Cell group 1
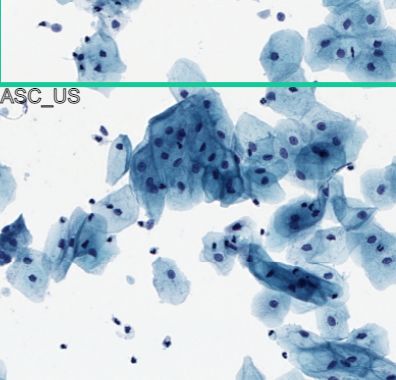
Papanicolaou-stained cervical cytology.
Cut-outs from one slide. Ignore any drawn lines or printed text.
The finding here is intermediate squamous cell(s).
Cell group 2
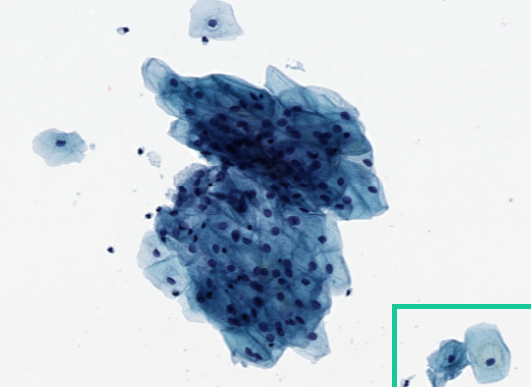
The finding here is ASC-US.
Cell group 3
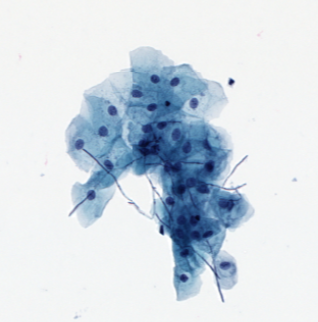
Read as Candida spp.
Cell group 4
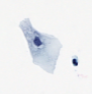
Intermediate squamous cell(s).
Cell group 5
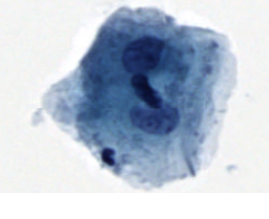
Seen here: Trichomonas vaginalis (category: organism).
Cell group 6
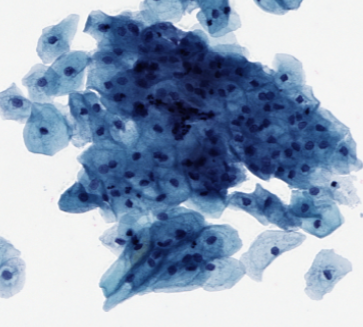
Intermediate squamous cell(s). Category: normal cellular component.